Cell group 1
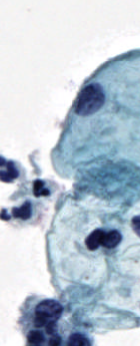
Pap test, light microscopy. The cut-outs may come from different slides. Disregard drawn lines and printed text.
Finding: intermediate squamous cell(s)
Category: normal cellular component
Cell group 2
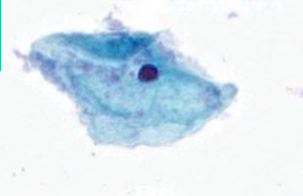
Finding: superficial squamous cell(s)
Category: normal cellular component